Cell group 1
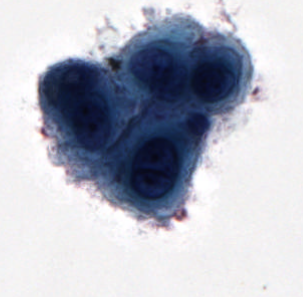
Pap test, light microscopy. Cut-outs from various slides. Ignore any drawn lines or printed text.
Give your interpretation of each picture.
HSIL.
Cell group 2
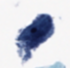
This shows shift in flora suggestive of bacterial vaginosis.
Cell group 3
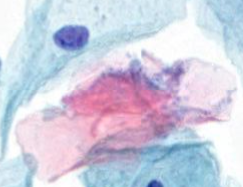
Seen here: keratotic change (category: non-neoplastic finding).
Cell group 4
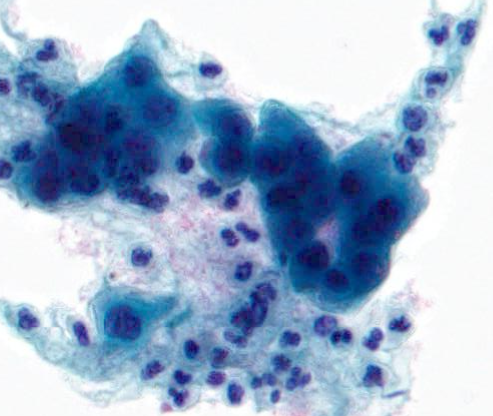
ASC-H. Category: epithelial cell abnormality, squamous.